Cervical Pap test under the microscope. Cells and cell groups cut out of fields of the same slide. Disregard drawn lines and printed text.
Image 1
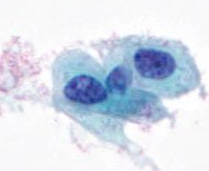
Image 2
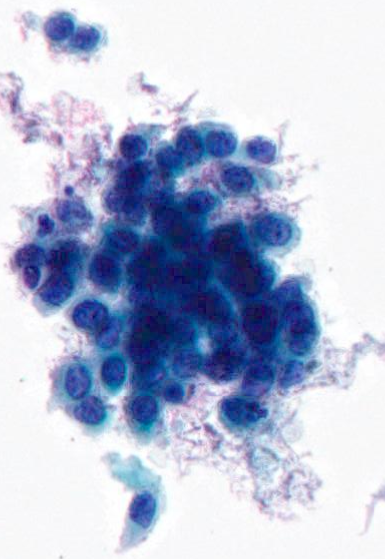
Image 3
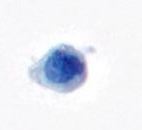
Image 1: atypical squamous cells, cannot exclude HSIL (ASC-H)
Image 2: high-grade squamous intraepithelial lesion (HSIL)
Image 3: high-grade squamous intraepithelial lesion (HSIL)